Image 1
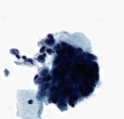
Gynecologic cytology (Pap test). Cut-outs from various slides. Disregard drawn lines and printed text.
Finding: high-grade squamous intraepithelial lesion (HSIL)
Category: epithelial cell abnormality, squamous
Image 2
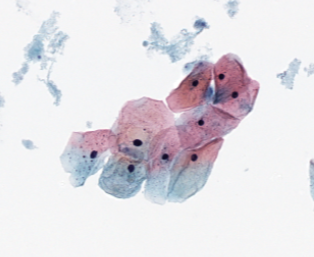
Finding: superficial squamous cell(s)
Category: normal cellular component
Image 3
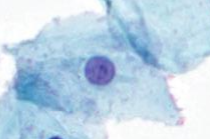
Finding: intermediate squamous cell(s)
Category: normal cellular component
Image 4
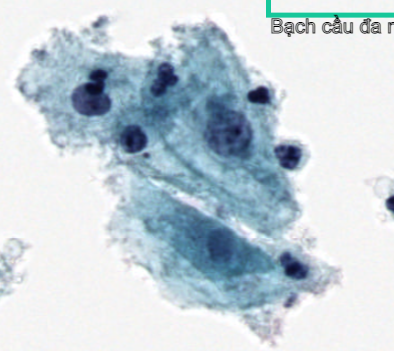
Finding: Gardnerella vaginalis (shift in flora suggestive of bacterial vaginosis)
Category: organism
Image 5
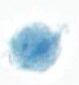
Finding: Trichomonas vaginalis
Category: organism
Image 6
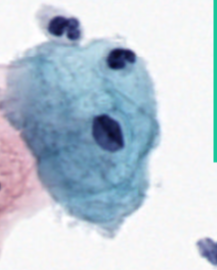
Finding: intermediate squamous cell(s)
Category: normal cellular component
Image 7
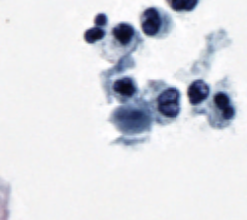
Finding: Trichomonas vaginalis
Category: organism
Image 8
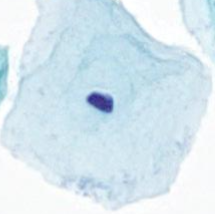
Finding: superficial squamous cell(s)
Category: normal cellular component